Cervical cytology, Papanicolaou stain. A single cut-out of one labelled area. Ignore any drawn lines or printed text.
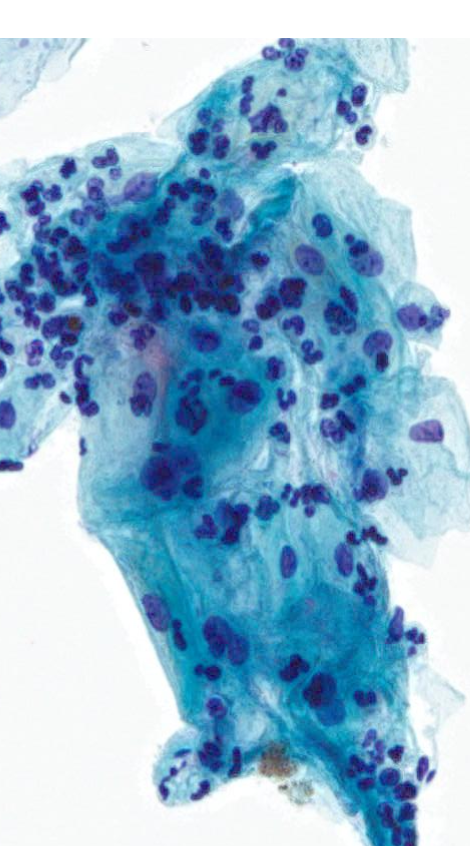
Finding: intermediate squamous cell(s)
Category: normal cellular component